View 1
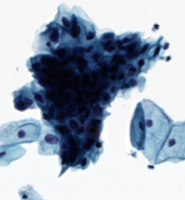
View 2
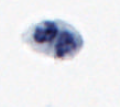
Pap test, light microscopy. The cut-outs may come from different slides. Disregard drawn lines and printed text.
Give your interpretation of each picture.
View 1: ASC-US
View 2: polymorphonuclear neutrophil(s)